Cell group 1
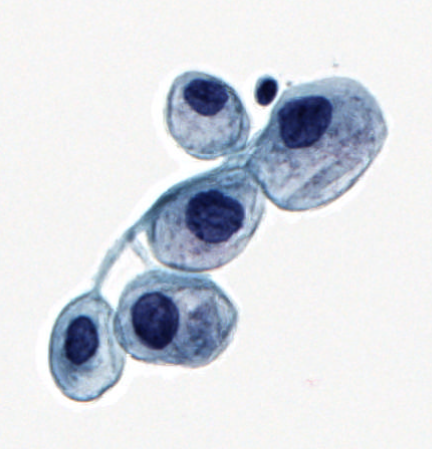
Papanicolaou-stained cervical cytology.
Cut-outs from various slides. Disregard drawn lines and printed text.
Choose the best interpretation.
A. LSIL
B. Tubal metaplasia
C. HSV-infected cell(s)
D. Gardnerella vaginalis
A. LSIL
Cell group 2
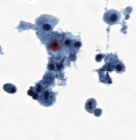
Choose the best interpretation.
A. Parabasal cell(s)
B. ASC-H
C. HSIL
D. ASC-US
A. Parabasal cell(s)